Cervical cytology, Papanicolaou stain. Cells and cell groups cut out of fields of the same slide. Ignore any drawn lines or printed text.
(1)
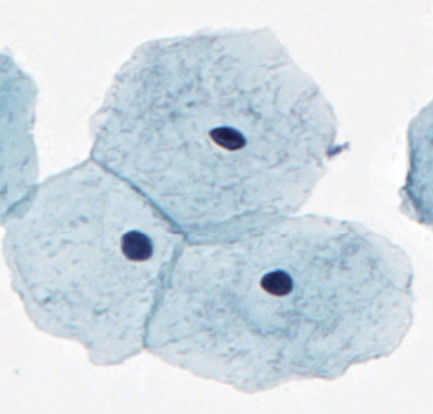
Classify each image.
Superficial squamous cell(s). Category: normal cellular component.
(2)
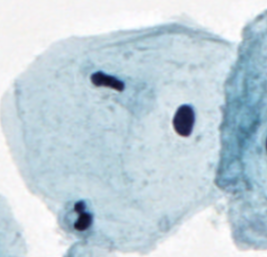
Interpretation: superficial squamous cell(s).
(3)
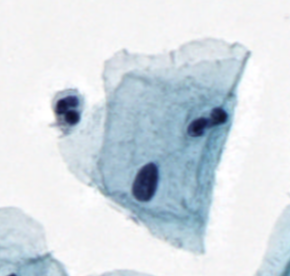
Intermediate squamous cell(s). Category: normal cellular component.
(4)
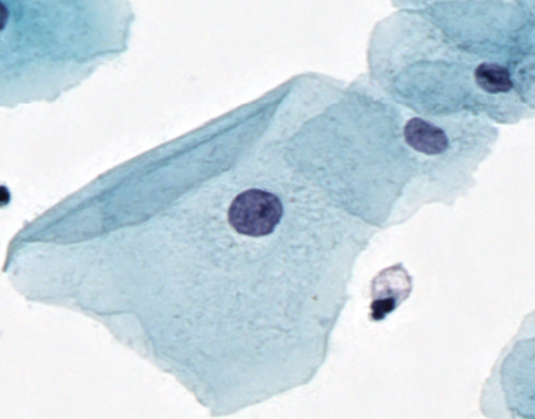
Interpretation: intermediate squamous cell(s).
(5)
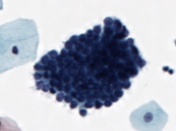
Seen here: endocervical cell(s) (category: normal cellular component).